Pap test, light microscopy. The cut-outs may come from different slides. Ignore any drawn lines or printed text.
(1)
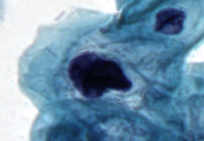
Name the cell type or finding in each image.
Read as LSIL.
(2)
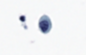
Seen here: HSIL (category: epithelial cell abnormality, squamous).
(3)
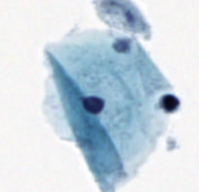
Seen here: intermediate squamous cell(s) (category: normal cellular component).
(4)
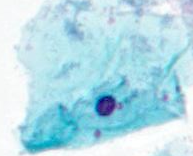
Read as superficial squamous cell(s).
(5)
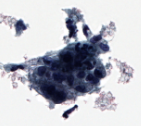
Seen here: HSIL (category: epithelial cell abnormality, squamous).
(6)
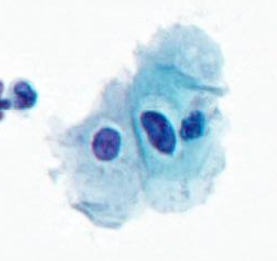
This shows LSIL.